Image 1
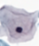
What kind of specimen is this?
Pap test, light microscopy.
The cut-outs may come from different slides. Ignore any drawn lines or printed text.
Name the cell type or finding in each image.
Seen here: superficial squamous cell(s) (category: normal cellular component).
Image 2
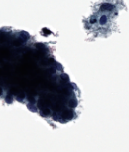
High-grade squamous intraepithelial lesion (HSIL).
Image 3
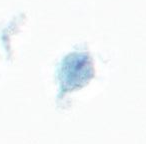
Seen here: Trichomonas vaginalis (category: organism).